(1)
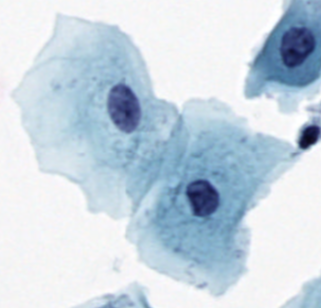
Papanicolaou-stained cervical cytology.
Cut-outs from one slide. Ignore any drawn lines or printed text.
Seen here: intermediate squamous cell(s) (category: normal cellular component).
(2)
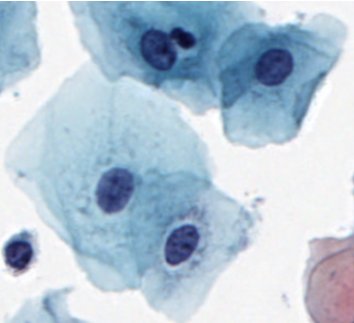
Read as intermediate squamous cell(s).
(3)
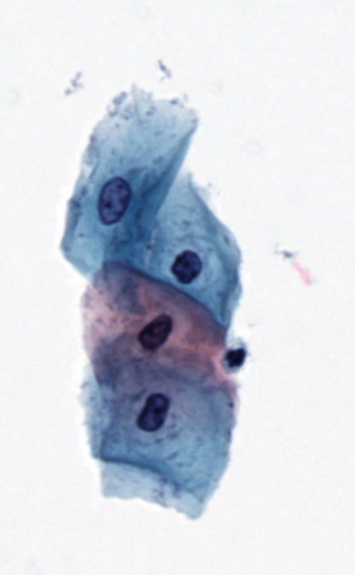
This shows intermediate squamous cell(s).
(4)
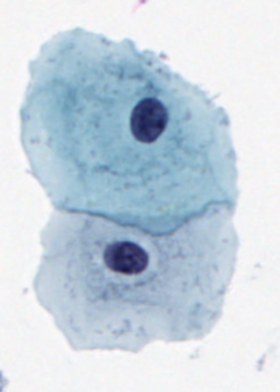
Seen here: intermediate squamous cell(s) (category: normal cellular component).
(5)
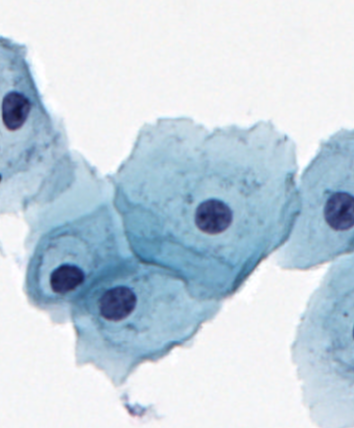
This shows intermediate squamous cell(s).
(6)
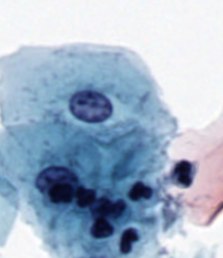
Intermediate squamous cell(s).
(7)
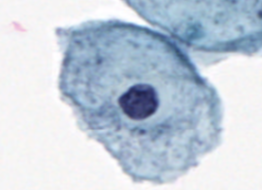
Intermediate squamous cell(s).
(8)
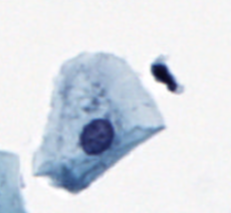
Read as intermediate squamous cell(s).